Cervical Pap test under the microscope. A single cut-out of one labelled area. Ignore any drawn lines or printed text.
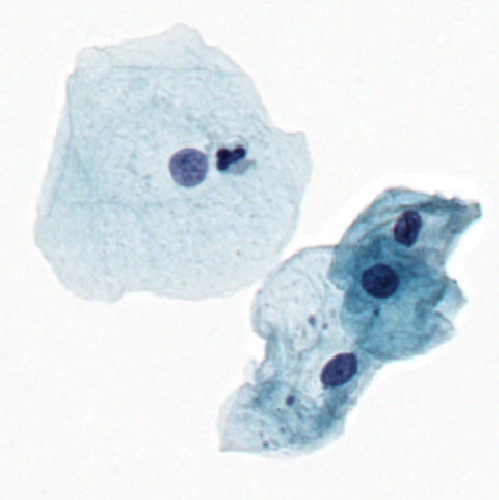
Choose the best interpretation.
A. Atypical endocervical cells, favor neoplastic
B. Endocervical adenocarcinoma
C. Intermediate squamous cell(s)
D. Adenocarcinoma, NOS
C. Intermediate squamous cell(s)